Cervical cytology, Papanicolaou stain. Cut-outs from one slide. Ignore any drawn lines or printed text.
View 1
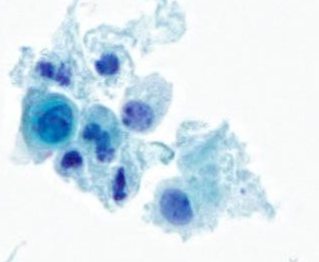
Read as parabasal cell(s).
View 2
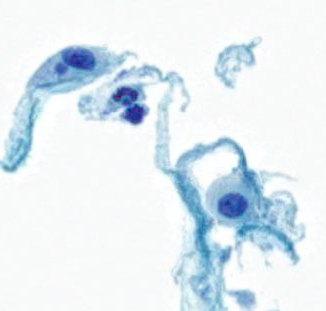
This shows parabasal cell(s).
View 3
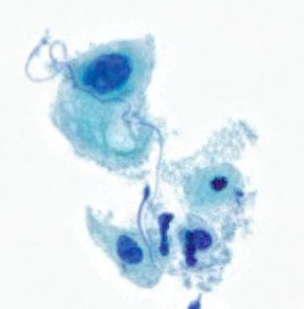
This shows squamous metaplasia.